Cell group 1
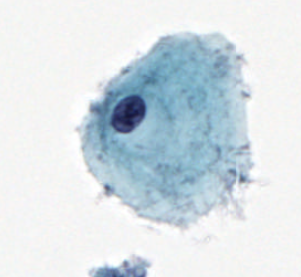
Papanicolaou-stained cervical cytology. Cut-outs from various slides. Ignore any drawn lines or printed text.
This shows intermediate squamous cell(s).
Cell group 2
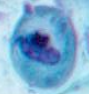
The finding here is squamous metaplasia.
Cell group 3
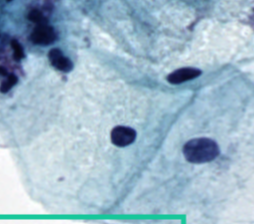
Superficial squamous cell(s).
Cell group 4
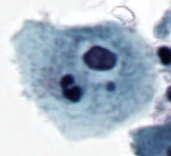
The finding here is squamous cell(s) with a perinuclear halo.
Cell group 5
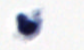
Interpretation: neutrophil(s).